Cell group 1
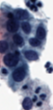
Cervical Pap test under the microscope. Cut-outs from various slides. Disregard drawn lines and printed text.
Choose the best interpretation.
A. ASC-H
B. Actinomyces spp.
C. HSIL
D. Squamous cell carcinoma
C. HSIL
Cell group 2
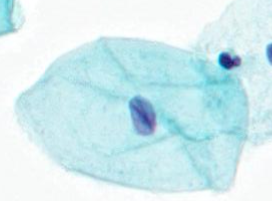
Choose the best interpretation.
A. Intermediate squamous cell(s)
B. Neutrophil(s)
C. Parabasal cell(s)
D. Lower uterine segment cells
A. Intermediate squamous cell(s)
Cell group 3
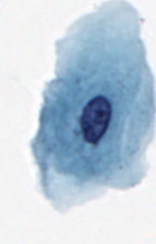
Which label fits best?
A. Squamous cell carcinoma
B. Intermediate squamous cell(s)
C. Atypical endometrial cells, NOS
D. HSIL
B. Intermediate squamous cell(s)